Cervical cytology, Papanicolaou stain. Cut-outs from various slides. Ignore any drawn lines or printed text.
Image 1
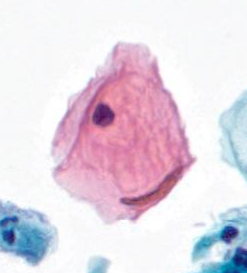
Finding: superficial squamous cell(s)
Category: normal cellular component
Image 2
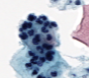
Finding: polymorphonuclear neutrophil(s)
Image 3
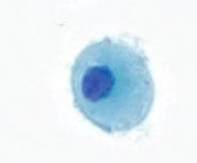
Finding: intermediate squamous cell(s)
Category: normal cellular component
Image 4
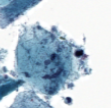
Finding: shift in flora suggestive of bacterial vaginosis
Category: organism
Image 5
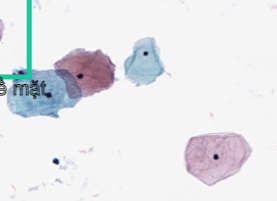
Finding: superficial squamous cell(s)
Category: normal cellular component
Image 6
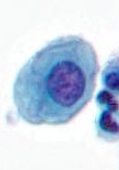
Finding: squamous metaplasia
Category: non-neoplastic finding